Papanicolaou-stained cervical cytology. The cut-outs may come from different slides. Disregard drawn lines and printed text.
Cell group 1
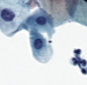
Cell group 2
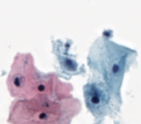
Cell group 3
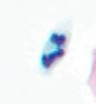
Cell group 1: squamous metaplasia
Cell group 2: Trichomonas vaginalis
Cell group 3: neutrophil(s)